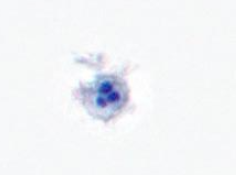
Gynecologic cytology (Pap test).
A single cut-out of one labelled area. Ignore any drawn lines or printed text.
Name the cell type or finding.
Read as neutrophil(s).